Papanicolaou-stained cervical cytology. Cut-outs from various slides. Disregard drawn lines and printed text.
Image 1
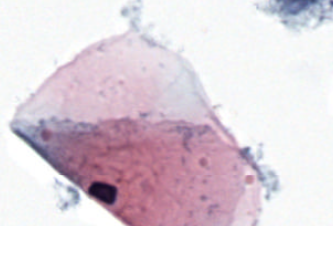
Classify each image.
Interpretation: superficial squamous cell(s).
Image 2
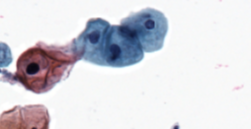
Interpretation: atypical squamous cells of undetermined significance (ASC-US).
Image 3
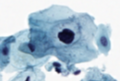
Interpretation: low-grade squamous intraepithelial lesion (LSIL).
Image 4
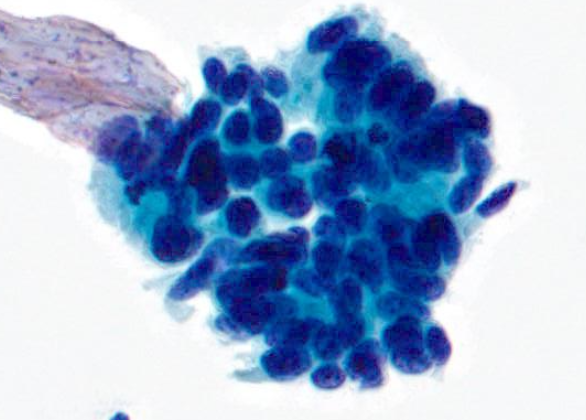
This shows atypical glandular cells, favor neoplastic.
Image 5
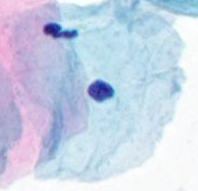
Superficial squamous cell(s). Category: normal cellular component.
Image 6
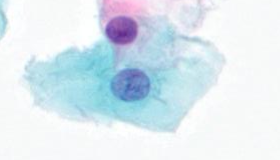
The finding here is atypical squamous cells of undetermined significance (ASC-US).
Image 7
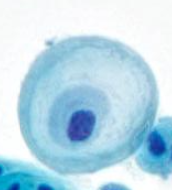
Intermediate squamous cell(s).
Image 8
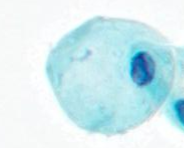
Read as parabasal cell(s).